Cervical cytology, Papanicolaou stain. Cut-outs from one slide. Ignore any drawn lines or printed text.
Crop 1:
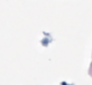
Trichomonas vaginalis. Category: organism.
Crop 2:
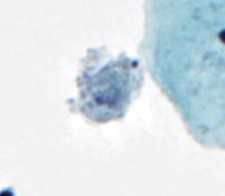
Read as Trichomonas vaginalis.
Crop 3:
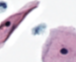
Trichomonas vaginalis. Category: organism.
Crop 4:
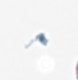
Seen here: Trichomonas vaginalis (category: organism).
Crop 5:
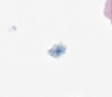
Seen here: Trichomonas vaginalis (category: organism).